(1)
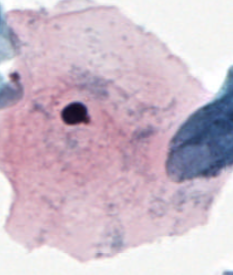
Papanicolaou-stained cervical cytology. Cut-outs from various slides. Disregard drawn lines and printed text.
This shows superficial squamous cell(s).
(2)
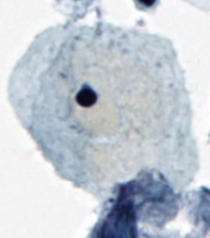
The finding here is superficial squamous cell(s).
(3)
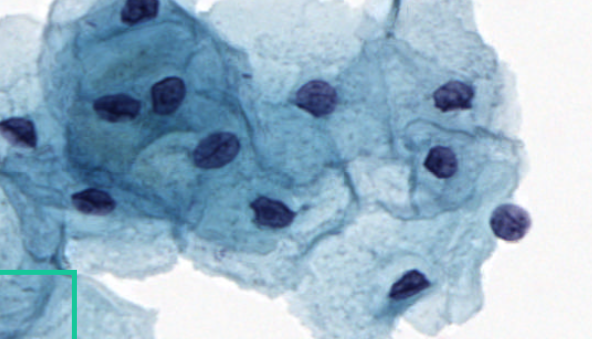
Seen here: intermediate squamous cell(s) (category: normal cellular component).
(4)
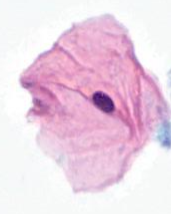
Seen here: superficial squamous cell(s) (category: normal cellular component).
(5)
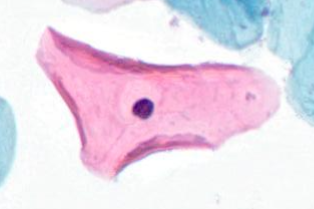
Superficial squamous cell(s).